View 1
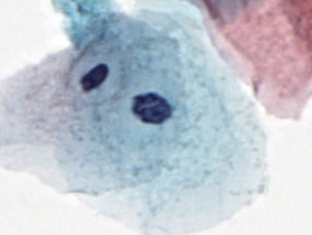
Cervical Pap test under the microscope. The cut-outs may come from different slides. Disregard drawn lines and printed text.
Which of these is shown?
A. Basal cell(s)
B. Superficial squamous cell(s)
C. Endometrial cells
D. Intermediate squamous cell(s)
D. Intermediate squamous cell(s)
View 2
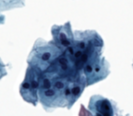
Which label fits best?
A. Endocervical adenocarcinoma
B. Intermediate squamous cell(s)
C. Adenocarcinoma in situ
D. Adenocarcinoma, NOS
B. Intermediate squamous cell(s)
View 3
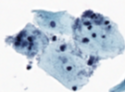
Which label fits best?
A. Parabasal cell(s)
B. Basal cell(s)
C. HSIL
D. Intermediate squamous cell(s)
D. Intermediate squamous cell(s)